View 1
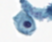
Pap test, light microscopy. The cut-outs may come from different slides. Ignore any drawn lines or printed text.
Read as ASC-US.
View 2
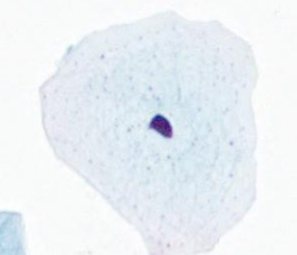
Read as superficial squamous cell(s).
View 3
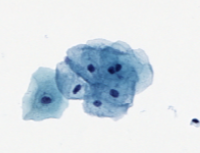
Intermediate squamous cell(s). Category: normal cellular component.
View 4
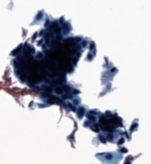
Squamous metaplasia. Category: non-neoplastic finding.
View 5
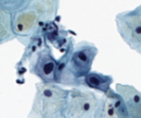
This shows low-grade squamous intraepithelial lesion (LSIL).
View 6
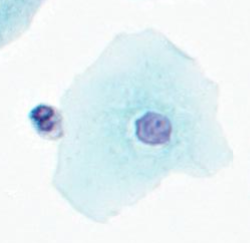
Intermediate squamous cell(s). Category: normal cellular component.